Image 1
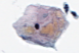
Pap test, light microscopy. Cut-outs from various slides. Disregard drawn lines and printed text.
Read as superficial squamous cell(s).
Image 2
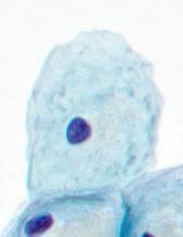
Interpretation: intermediate squamous cell(s).
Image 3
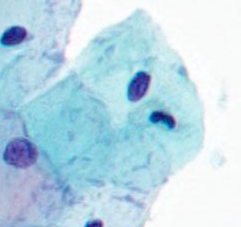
Interpretation: intermediate squamous cell(s).
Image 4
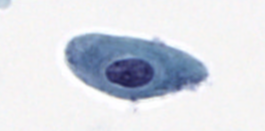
This shows parabasal cell(s).
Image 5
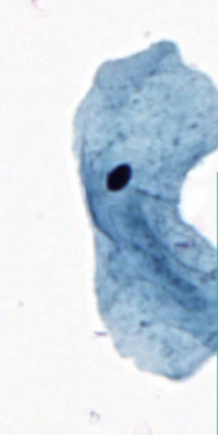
Read as superficial squamous cell(s).
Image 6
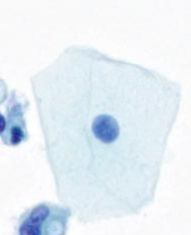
Intermediate squamous cell(s). Category: normal cellular component.